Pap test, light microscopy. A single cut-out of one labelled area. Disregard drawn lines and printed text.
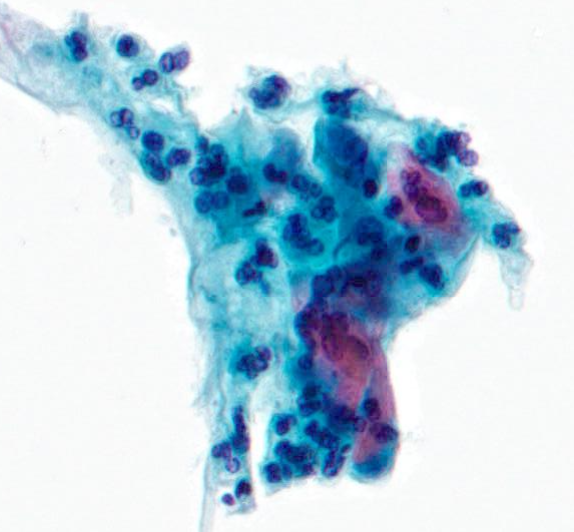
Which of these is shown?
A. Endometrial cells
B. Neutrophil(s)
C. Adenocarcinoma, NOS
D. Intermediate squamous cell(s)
B. Neutrophil(s)